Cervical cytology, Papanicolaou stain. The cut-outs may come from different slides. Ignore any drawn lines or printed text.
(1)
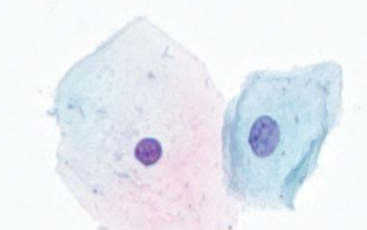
Intermediate squamous cell(s).
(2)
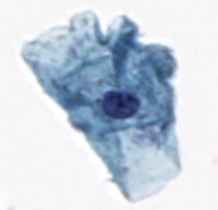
Intermediate squamous cell(s). Category: normal cellular component.
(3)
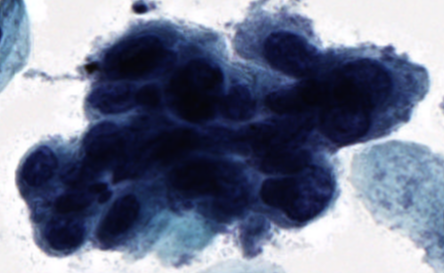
Read as high-grade squamous intraepithelial lesion (HSIL).
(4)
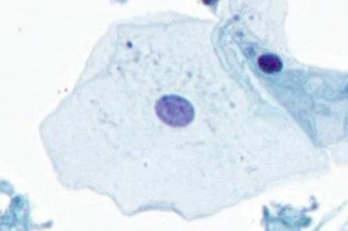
The finding here is intermediate squamous cell(s).
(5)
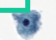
Interpretation: squamous metaplasia.
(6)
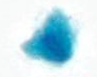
Read as Trichomonas vaginalis.
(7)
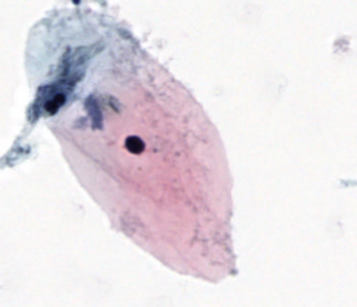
Superficial squamous cell(s). Category: normal cellular component.
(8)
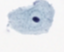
The finding here is superficial squamous cell(s).